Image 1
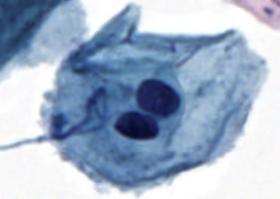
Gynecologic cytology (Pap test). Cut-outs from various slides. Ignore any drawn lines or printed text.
ASC-US. Category: epithelial cell abnormality, squamous.
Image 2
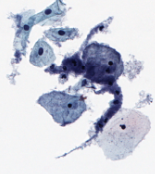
Shift in flora suggestive of bacterial vaginosis. Category: organism.